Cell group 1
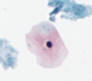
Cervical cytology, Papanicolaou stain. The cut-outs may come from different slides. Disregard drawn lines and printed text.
Read as superficial squamous cell(s).
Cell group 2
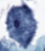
Interpretation: Gardnerella vaginalis.
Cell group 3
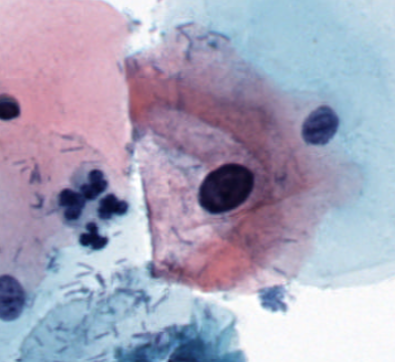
Read as low-grade squamous intraepithelial lesion (LSIL).
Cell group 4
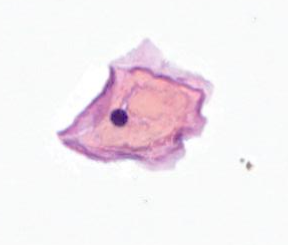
Seen here: superficial squamous cell(s) (category: normal cellular component).
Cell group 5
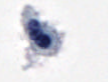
The finding here is polymorphonuclear neutrophil(s).